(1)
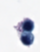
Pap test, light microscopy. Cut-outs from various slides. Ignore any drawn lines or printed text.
Interpretation: atypical squamous cells, cannot exclude HSIL (ASC-H).
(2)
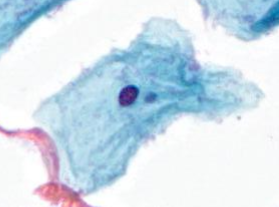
Seen here: superficial squamous cell(s) (category: normal cellular component).
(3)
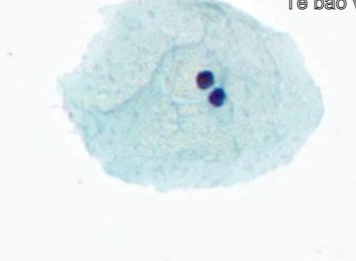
Superficial squamous cell(s).
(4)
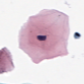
This shows superficial squamous cell(s).
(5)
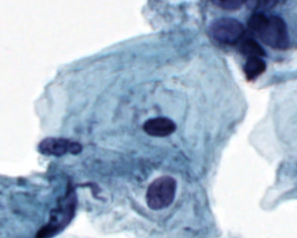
The finding here is superficial squamous cell(s).